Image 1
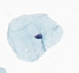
Papanicolaou-stained cervical cytology.
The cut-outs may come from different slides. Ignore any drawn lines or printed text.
Seen here: superficial squamous cell(s) (category: normal cellular component).
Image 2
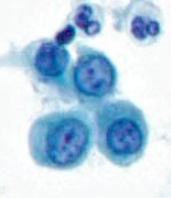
ASC-H. Category: epithelial cell abnormality, squamous.
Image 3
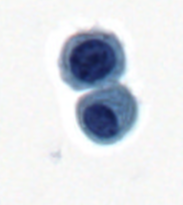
The finding here is HSIL.
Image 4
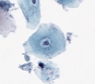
The finding here is squamous cell(s) with a perinuclear halo.
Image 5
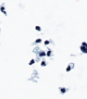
Interpretation: polymorphonuclear neutrophil(s).